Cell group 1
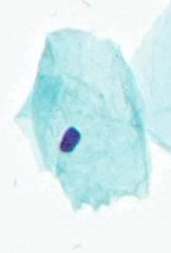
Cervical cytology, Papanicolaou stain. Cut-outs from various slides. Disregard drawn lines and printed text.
Superficial squamous cell(s).
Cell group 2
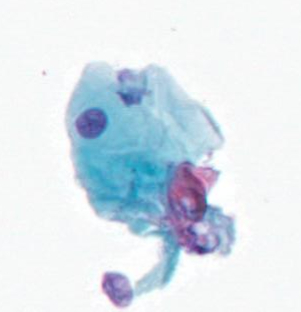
Interpretation: intermediate squamous cell(s).
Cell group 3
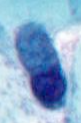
Endocervical cell(s).
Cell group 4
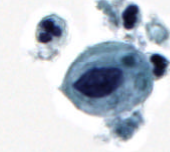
The finding here is parabasal cell(s).
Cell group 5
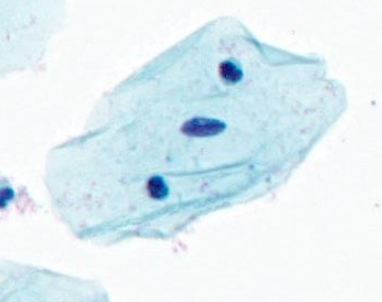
Interpretation: superficial squamous cell(s).
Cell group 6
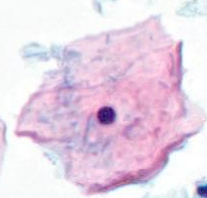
Seen here: superficial squamous cell(s) (category: normal cellular component).
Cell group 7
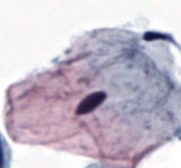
Seen here: superficial squamous cell(s) (category: normal cellular component).
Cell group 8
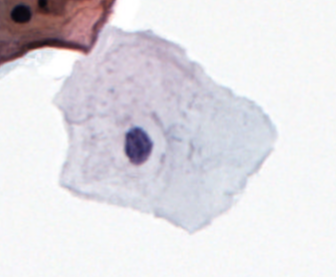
Superficial squamous cell(s).